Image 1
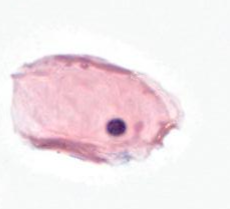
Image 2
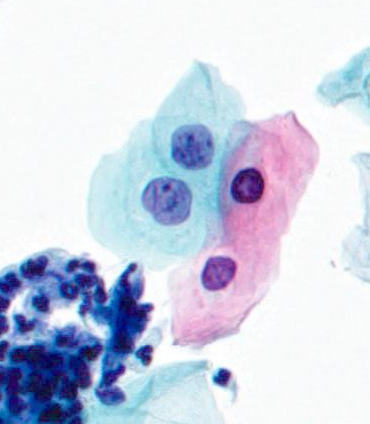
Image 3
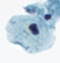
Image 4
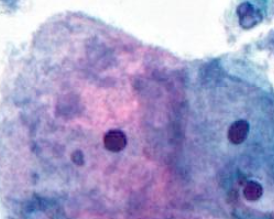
Cervical Pap test under the microscope.
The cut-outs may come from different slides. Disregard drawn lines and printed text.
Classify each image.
Image 1: superficial squamous cell(s)
Image 2: LSIL
Image 3: ASC-US
Image 4: Gardnerella vaginalis (shift in flora suggestive of bacterial vaginosis)